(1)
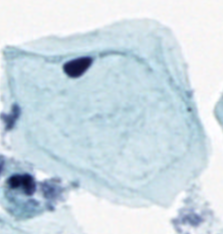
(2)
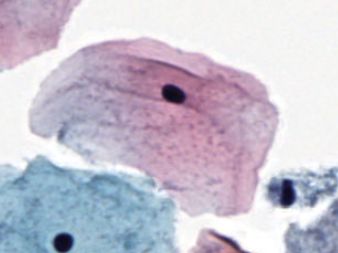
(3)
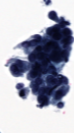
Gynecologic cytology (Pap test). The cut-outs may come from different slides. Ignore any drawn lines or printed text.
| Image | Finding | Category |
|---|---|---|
| 1 | superficial squamous cell(s) | normal cellular component |
| 2 | superficial squamous cell(s) | normal cellular component |
| 3 | high-grade squamous intraepithelial lesion (HSIL) | epithelial cell abnormality, squamous |